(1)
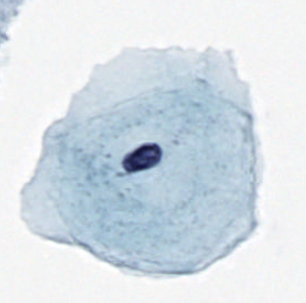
Cervical cytology, Papanicolaou stain.
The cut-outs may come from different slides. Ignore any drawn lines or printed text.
The finding here is intermediate squamous cell(s).
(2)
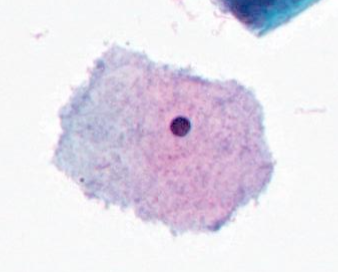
Superficial squamous cell(s).
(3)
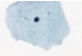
The finding here is superficial squamous cell(s).